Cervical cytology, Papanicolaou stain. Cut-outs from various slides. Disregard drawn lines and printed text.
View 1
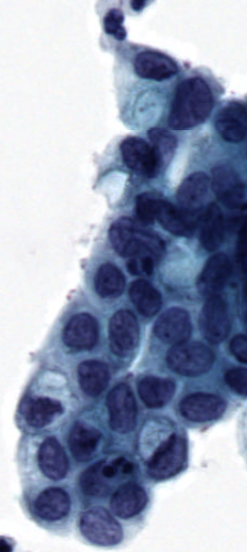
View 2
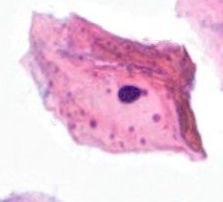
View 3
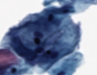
{"view_1": "ASC-H", "view_2": "superficial squamous cell(s)", "view_3": "Gardnerella vaginalis"}